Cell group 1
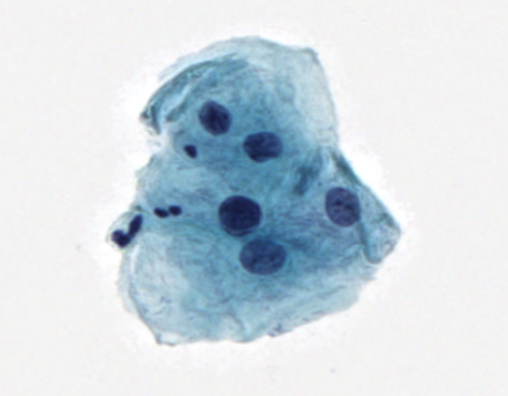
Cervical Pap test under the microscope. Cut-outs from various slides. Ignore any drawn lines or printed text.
Intermediate squamous cell(s). Category: normal cellular component.
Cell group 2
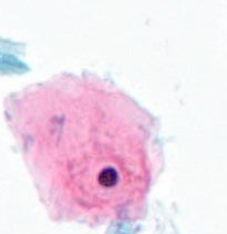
Interpretation: superficial squamous cell(s).
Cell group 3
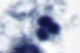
Polymorphonuclear neutrophil(s).
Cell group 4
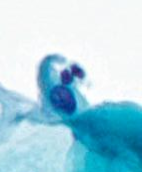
Read as squamous metaplasia.
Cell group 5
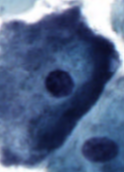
Seen here: intermediate squamous cell(s) (category: normal cellular component).